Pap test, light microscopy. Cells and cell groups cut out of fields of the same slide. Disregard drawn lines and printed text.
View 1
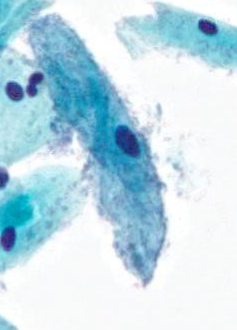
Gardnerella vaginalis.
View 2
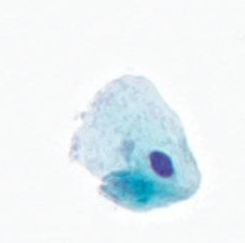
This shows intermediate squamous cell(s).
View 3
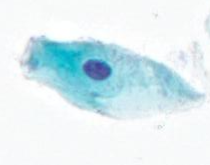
Intermediate squamous cell(s). Category: normal cellular component.
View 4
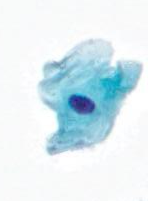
Seen here: intermediate squamous cell(s) (category: normal cellular component).
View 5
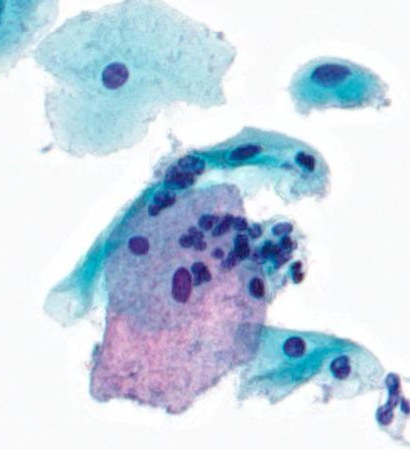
This shows intermediate squamous cell(s).
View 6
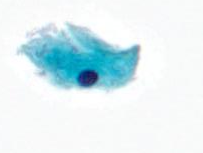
Superficial squamous cell(s). Category: normal cellular component.